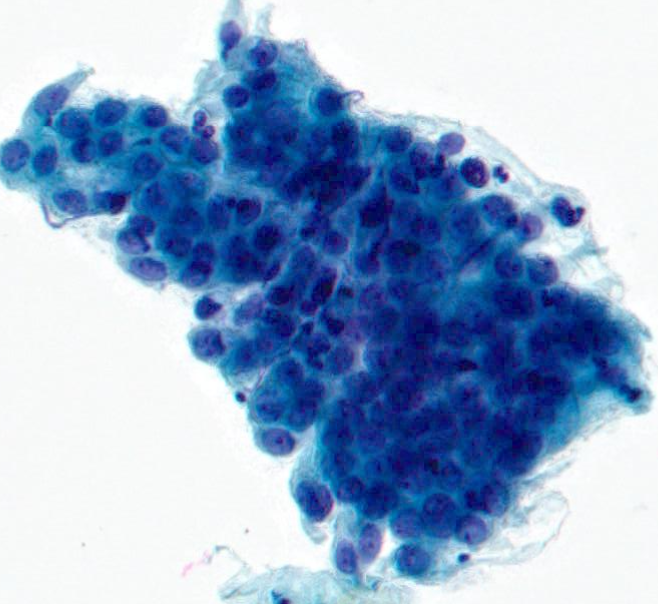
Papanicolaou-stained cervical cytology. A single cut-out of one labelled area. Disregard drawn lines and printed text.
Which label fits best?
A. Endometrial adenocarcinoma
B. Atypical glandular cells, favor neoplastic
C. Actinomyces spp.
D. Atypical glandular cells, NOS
B. Atypical glandular cells, favor neoplastic